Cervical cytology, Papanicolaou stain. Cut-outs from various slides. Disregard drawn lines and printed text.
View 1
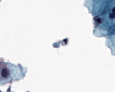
Read as Trichomonas vaginalis.
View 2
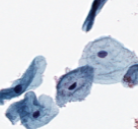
Intermediate squamous cell(s). Category: normal cellular component.
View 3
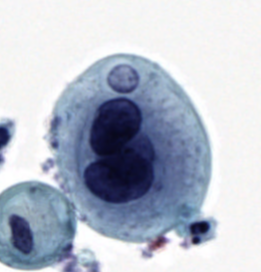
Read as HSIL.
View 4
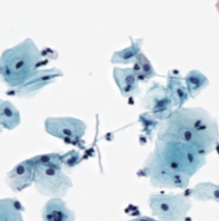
Seen here: Candida spp. (category: organism).
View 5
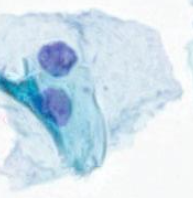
Seen here: intermediate squamous cell(s) (category: normal cellular component).